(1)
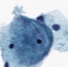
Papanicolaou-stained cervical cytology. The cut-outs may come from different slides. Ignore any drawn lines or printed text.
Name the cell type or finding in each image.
Gardnerella vaginalis (shift in flora suggestive of bacterial vaginosis). Category: organism.
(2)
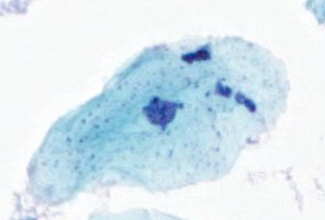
The finding here is intermediate squamous cell(s).
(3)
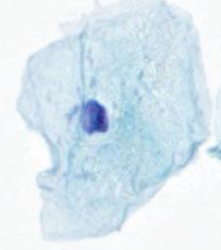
Interpretation: intermediate squamous cell(s).
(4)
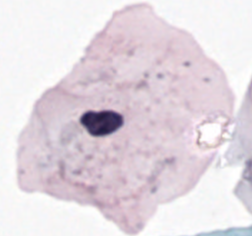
Seen here: superficial squamous cell(s) (category: normal cellular component).